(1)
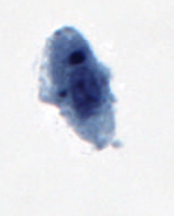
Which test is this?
Papanicolaou-stained cervical cytology.
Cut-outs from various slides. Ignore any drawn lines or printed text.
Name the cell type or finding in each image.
Read as parabasal cell(s).
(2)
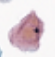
This shows superficial squamous cell(s).
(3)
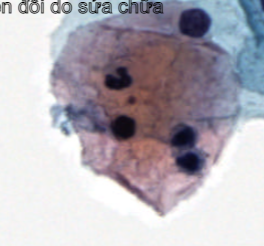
Read as superficial squamous cell(s).
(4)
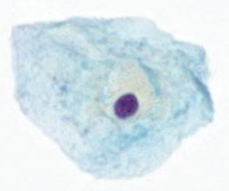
Seen here: superficial squamous cell(s) (category: normal cellular component).
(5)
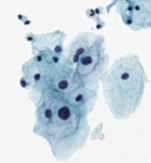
Interpretation: intermediate squamous cell(s).